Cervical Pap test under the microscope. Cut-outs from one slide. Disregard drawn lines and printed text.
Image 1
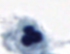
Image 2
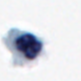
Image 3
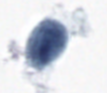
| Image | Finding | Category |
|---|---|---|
| 1 | neutrophil(s) | - |
| 2 | neutrophil(s) | - |
| 3 | Trichomonas vaginalis | organism |